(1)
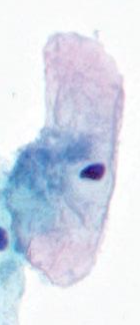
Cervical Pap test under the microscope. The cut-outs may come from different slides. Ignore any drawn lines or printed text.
Superficial squamous cell(s). Category: normal cellular component.
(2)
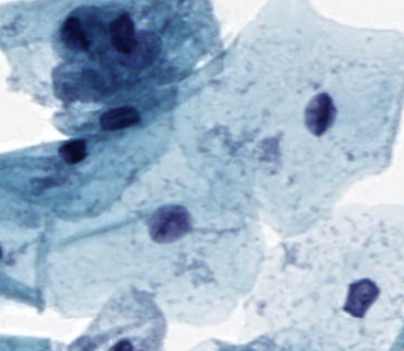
Intermediate squamous cell(s).
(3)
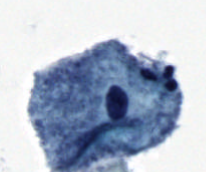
This shows Gardnerella vaginalis (shift in flora suggestive of bacterial vaginosis).
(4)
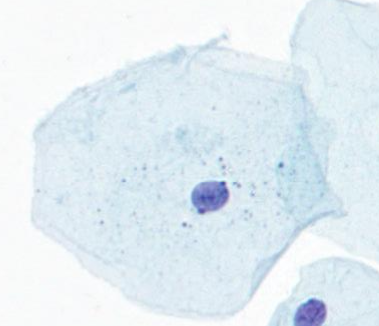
Seen here: intermediate squamous cell(s) (category: normal cellular component).